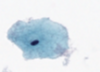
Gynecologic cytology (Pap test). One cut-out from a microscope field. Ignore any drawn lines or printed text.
Finding: superficial squamous cell(s)
Category: normal cellular component